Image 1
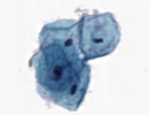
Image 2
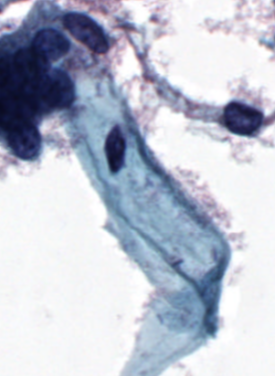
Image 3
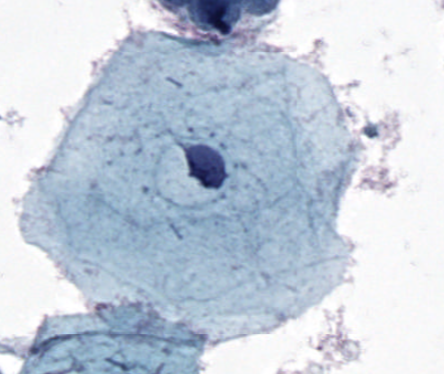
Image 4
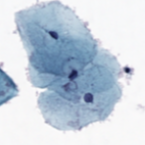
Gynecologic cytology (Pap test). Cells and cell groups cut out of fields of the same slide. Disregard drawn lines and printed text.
Image 1: intermediate squamous cell(s)
Image 2: intermediate squamous cell(s)
Image 3: intermediate squamous cell(s)
Image 4: intermediate squamous cell(s)